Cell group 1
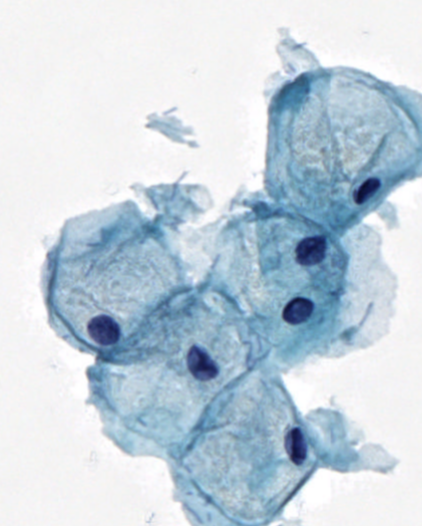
Cervical cytology, Papanicolaou stain.
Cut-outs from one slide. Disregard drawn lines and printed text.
Intermediate squamous cell(s).
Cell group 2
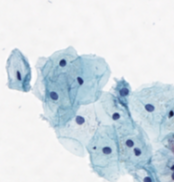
Intermediate squamous cell(s). Category: normal cellular component.
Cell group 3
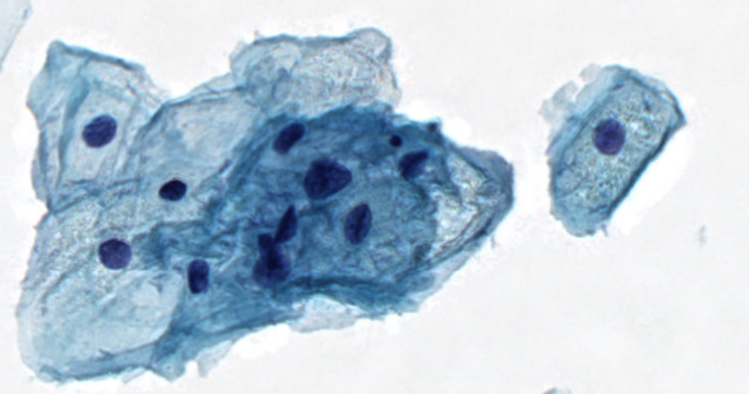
The finding here is intermediate squamous cell(s).
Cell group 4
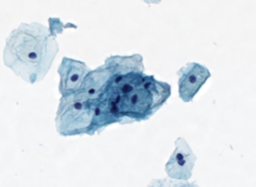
Intermediate squamous cell(s). Category: normal cellular component.